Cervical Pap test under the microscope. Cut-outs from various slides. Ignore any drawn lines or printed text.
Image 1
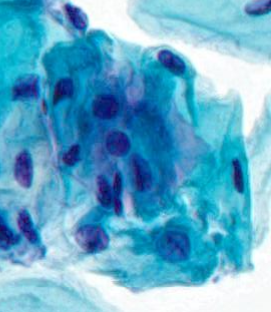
{"finding": "intermediate squamous cell(s)", "category": "normal cellular component"}
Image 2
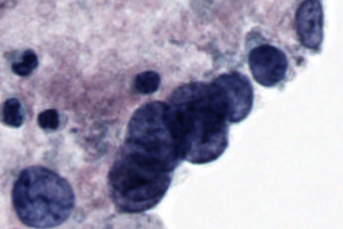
{"finding": "HSIL", "category": "epithelial cell abnormality, squamous"}